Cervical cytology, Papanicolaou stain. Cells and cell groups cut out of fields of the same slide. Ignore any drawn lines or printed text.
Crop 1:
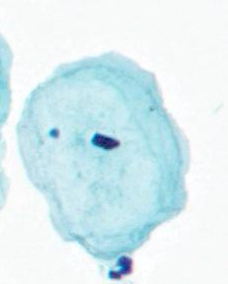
Seen here: superficial squamous cell(s) (category: normal cellular component).
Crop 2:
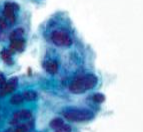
Endocervical cell(s).
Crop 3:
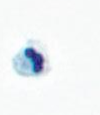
Read as polymorphonuclear neutrophil(s).